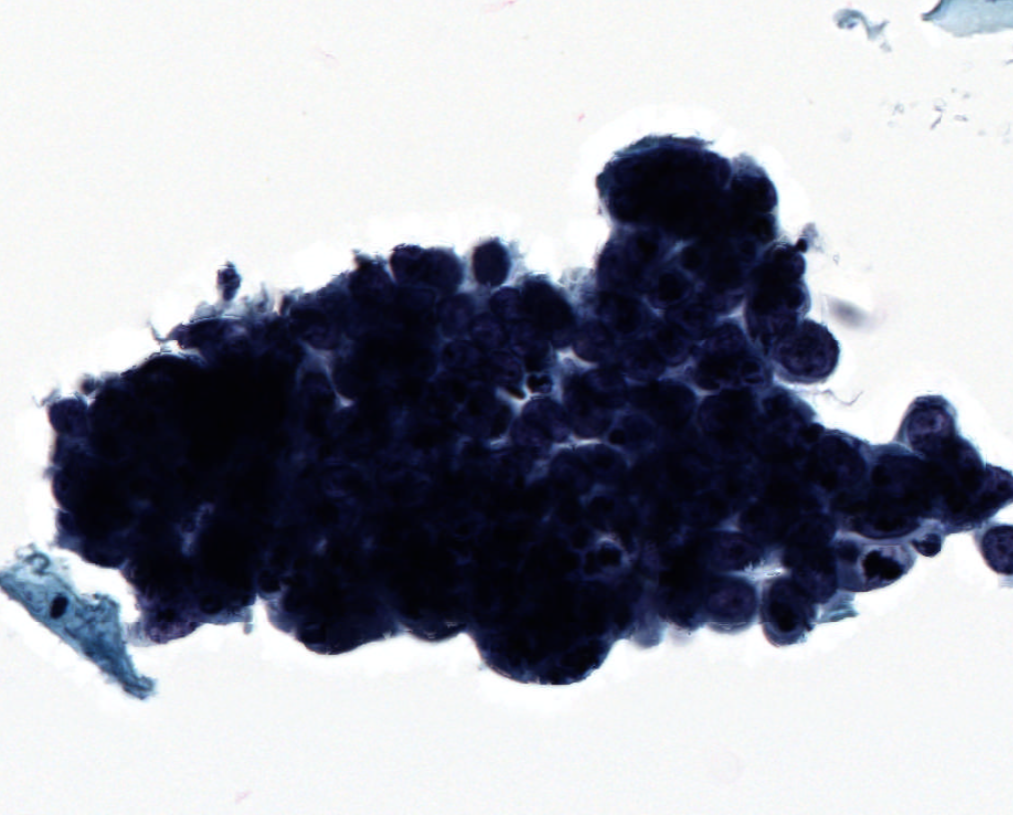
Gynecologic cytology (Pap test).
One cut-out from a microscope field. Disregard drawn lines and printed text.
Read as adenocarcinoma, not otherwise specified.